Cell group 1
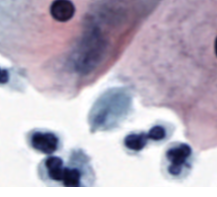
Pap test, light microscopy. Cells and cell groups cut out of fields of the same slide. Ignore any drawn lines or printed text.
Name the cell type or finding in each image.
Seen here: Trichomonas vaginalis (category: organism).
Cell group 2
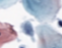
The finding here is Trichomonas vaginalis.
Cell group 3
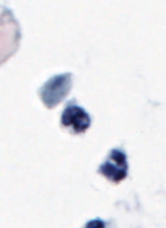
The finding here is Trichomonas vaginalis.
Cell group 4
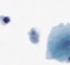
The finding here is Trichomonas vaginalis.
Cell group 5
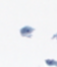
Read as Trichomonas vaginalis.
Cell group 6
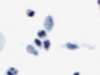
Trichomonas vaginalis.
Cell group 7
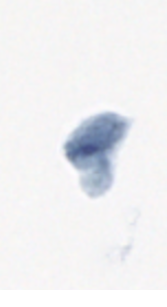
Interpretation: Trichomonas vaginalis.
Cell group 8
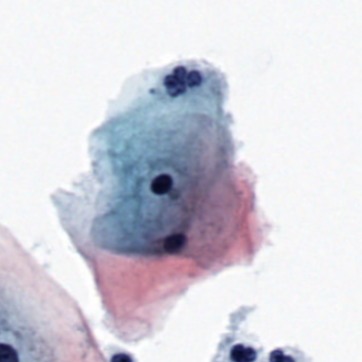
This shows superficial squamous cell(s).